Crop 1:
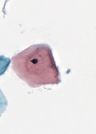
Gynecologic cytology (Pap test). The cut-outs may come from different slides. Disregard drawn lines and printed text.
This shows superficial squamous cell(s).
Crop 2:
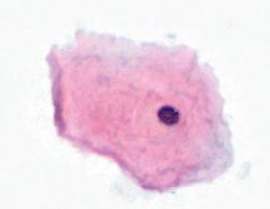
This shows superficial squamous cell(s).
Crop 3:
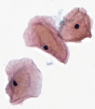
The finding here is superficial squamous cell(s).
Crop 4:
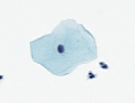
Intermediate squamous cell(s). Category: normal cellular component.
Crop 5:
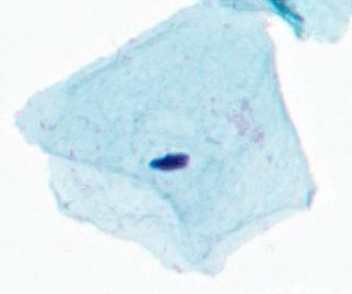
Superficial squamous cell(s). Category: normal cellular component.
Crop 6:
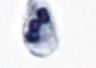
Polymorphonuclear neutrophil(s).